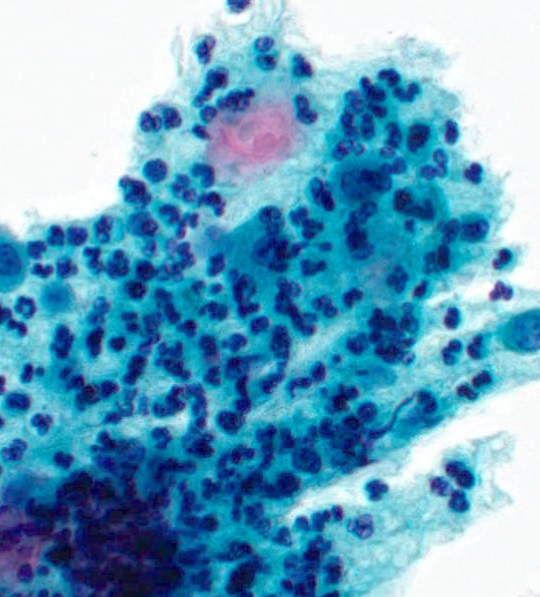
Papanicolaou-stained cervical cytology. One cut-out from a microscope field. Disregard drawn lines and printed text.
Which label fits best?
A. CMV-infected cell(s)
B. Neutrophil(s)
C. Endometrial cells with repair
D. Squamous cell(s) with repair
B. Neutrophil(s)